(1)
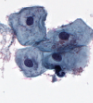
Papanicolaou-stained cervical cytology.
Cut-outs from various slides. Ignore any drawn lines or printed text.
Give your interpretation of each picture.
Seen here: intermediate squamous cell(s) (category: normal cellular component).
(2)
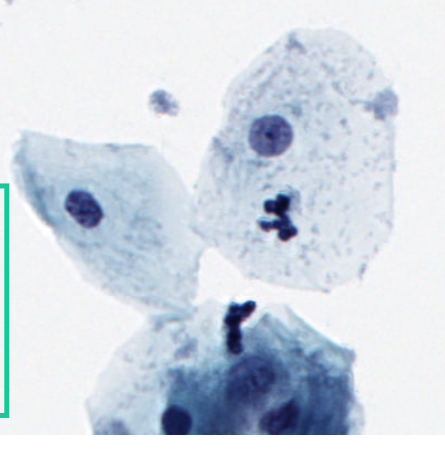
Read as intermediate squamous cell(s).
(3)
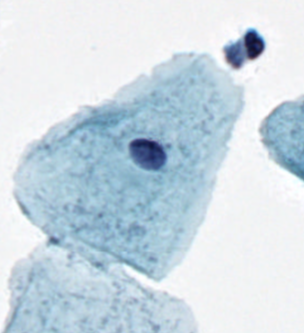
Interpretation: intermediate squamous cell(s).
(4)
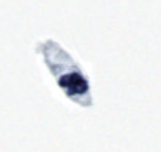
Interpretation: polymorphonuclear neutrophil(s).
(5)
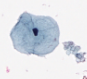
The finding here is intermediate squamous cell(s).
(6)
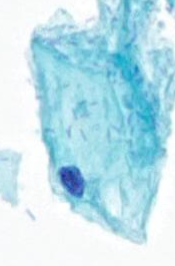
Seen here: superficial squamous cell(s) (category: normal cellular component).